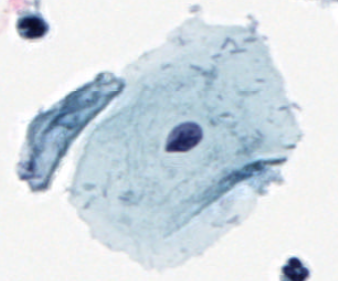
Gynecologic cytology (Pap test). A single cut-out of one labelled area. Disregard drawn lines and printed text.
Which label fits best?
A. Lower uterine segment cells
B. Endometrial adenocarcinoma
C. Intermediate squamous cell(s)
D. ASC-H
C. Intermediate squamous cell(s)